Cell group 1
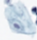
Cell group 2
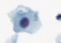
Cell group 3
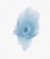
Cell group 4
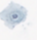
Gynecologic cytology (Pap test).
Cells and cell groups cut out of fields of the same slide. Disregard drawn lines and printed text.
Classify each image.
Cell group 1: squamous cell(s) with a perinuclear halo
Cell group 2: squamous cell(s) with repair
Cell group 3: squamous cell(s) with a perinuclear halo
Cell group 4: squamous cell(s) with a perinuclear halo